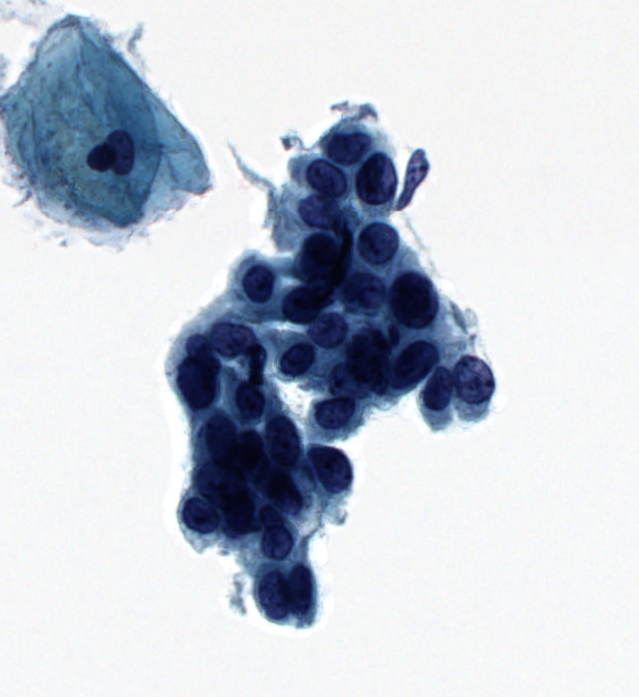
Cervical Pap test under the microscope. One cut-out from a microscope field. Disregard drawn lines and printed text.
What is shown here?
HSIL.